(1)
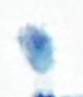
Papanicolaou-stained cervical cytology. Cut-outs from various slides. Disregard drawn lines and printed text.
Trichomonas vaginalis.
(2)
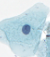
This shows intermediate squamous cell(s).